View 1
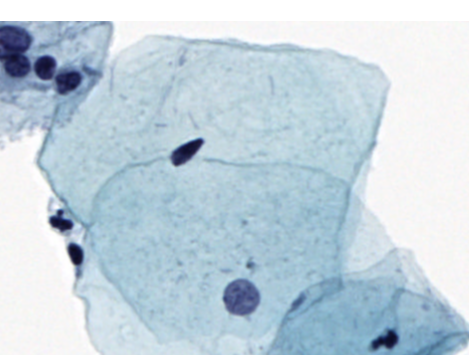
Gynecologic cytology (Pap test).
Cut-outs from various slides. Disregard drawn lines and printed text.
Finding: superficial squamous cell(s)
Category: normal cellular component
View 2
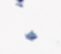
Finding: Trichomonas vaginalis
Category: organism
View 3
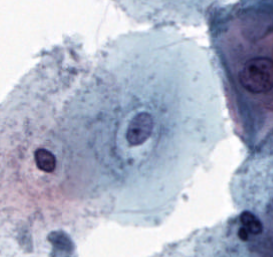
Finding: squamous cell(s) with a perinuclear halo
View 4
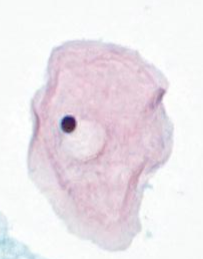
Finding: superficial squamous cell(s)
Category: normal cellular component
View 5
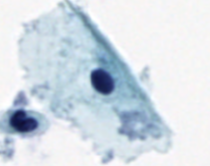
Finding: superficial squamous cell(s)
Category: normal cellular component
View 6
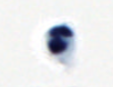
Finding: polymorphonuclear neutrophil(s)
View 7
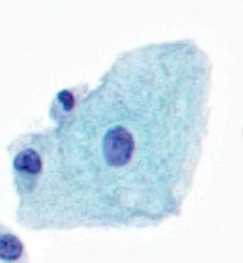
Finding: intermediate squamous cell(s)
Category: normal cellular component
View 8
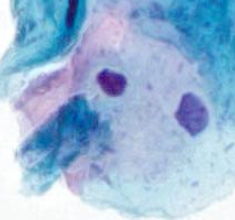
Finding: superficial squamous cell(s)
Category: normal cellular component